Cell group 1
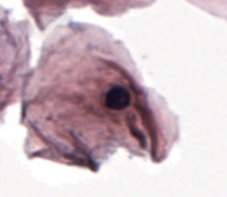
Gynecologic cytology (Pap test).
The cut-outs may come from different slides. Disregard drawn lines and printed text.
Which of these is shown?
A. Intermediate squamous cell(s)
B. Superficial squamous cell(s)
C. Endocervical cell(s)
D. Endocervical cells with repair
B. Superficial squamous cell(s)
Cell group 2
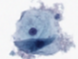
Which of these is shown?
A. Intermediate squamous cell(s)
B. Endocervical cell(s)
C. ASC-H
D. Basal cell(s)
A. Intermediate squamous cell(s)